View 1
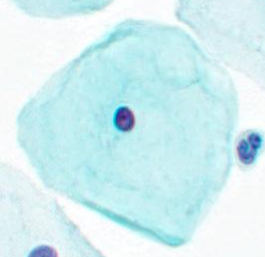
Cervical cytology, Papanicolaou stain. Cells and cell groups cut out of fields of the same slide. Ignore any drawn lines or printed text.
Finding: superficial squamous cell(s)
Category: normal cellular component
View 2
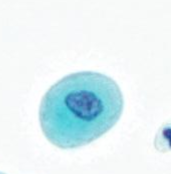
Finding: squamous metaplasia
Category: non-neoplastic finding
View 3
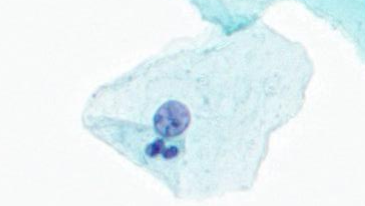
Finding: intermediate squamous cell(s)
Category: normal cellular component
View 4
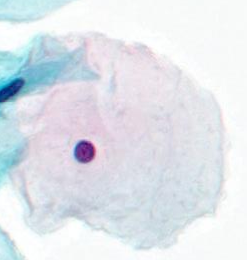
Finding: superficial squamous cell(s)
Category: normal cellular component